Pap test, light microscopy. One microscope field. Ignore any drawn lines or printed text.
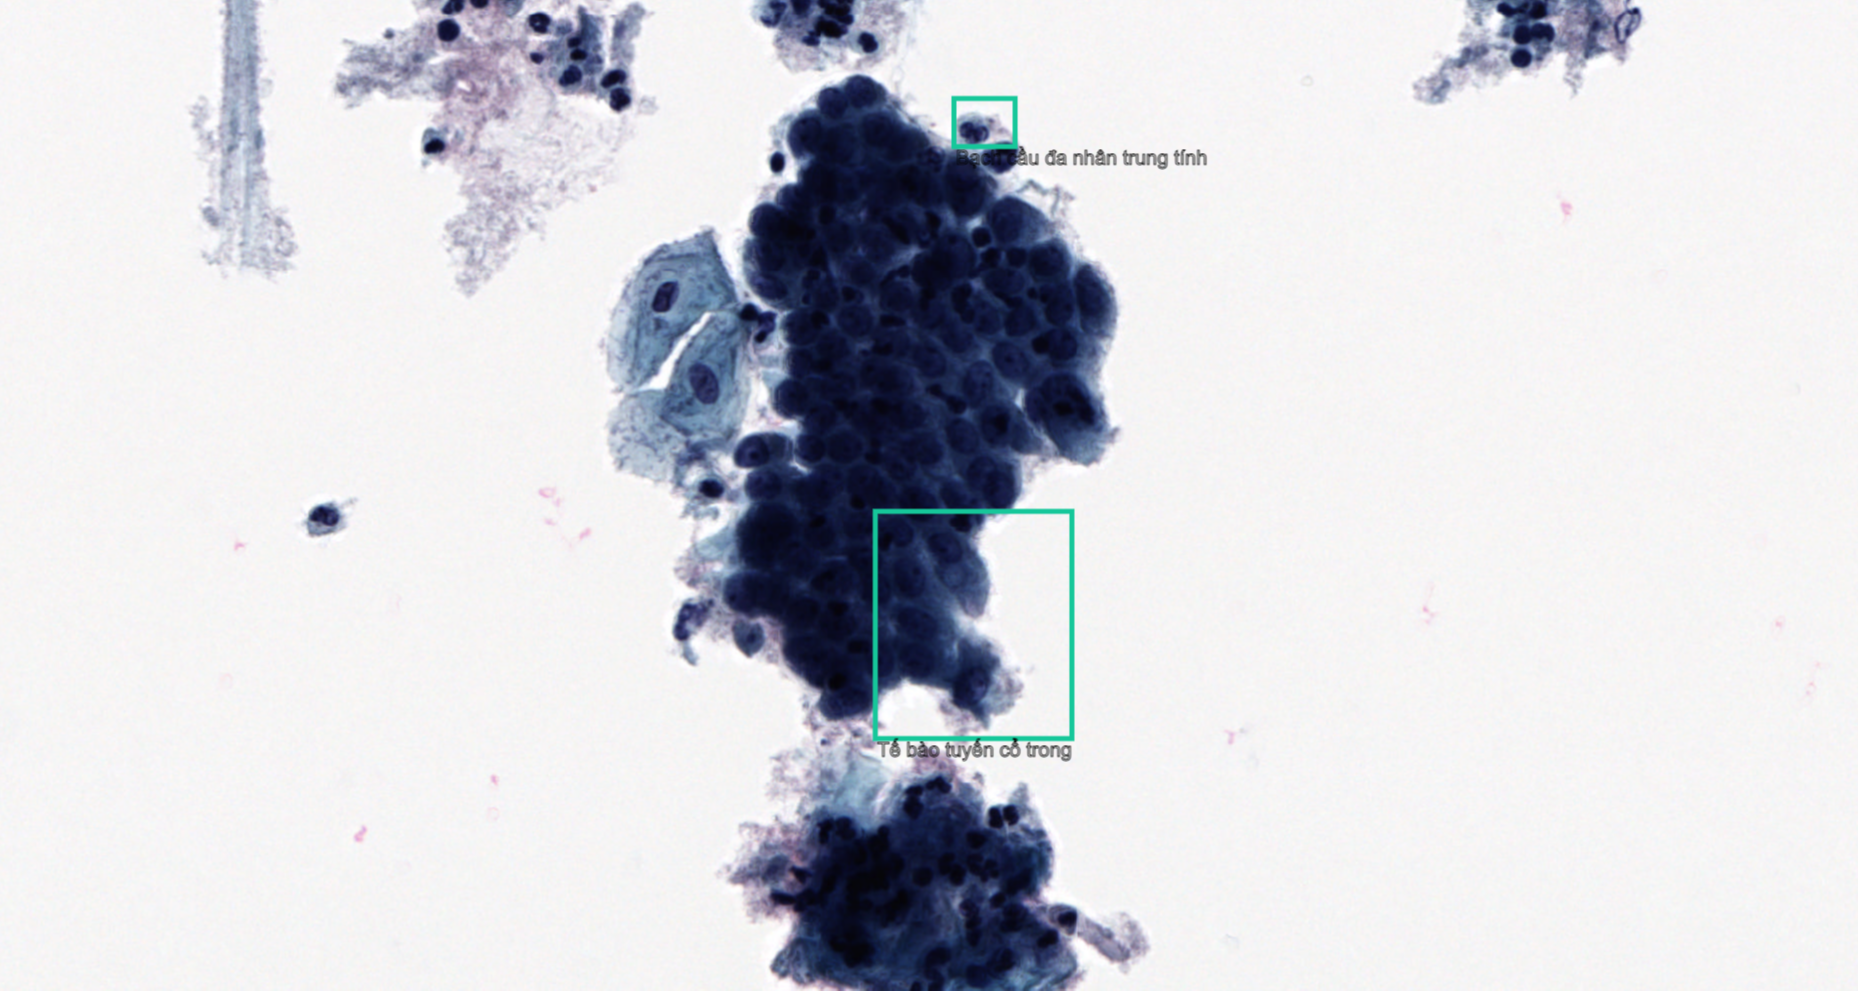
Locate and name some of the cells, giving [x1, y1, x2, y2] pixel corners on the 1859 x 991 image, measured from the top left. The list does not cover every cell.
- [286, 499, 376, 558]: neutrophil(s)
- [609, 234, 699, 339]: intermediate squamous cell(s)
- [665, 55, 1167, 747]: endocervical glandular cell(s)
- [954, 99, 1016, 147]: neutrophil(s)